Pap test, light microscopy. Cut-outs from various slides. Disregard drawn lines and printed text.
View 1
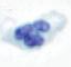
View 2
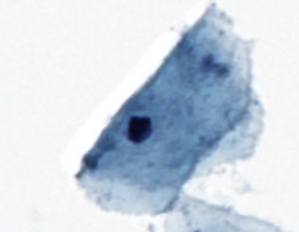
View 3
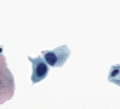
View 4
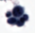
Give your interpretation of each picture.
View 1: neutrophil(s)
View 2: superficial squamous cell(s)
View 3: atypical squamous cells, cannot exclude HSIL (ASC-H)
View 4: endocervical cells with repair